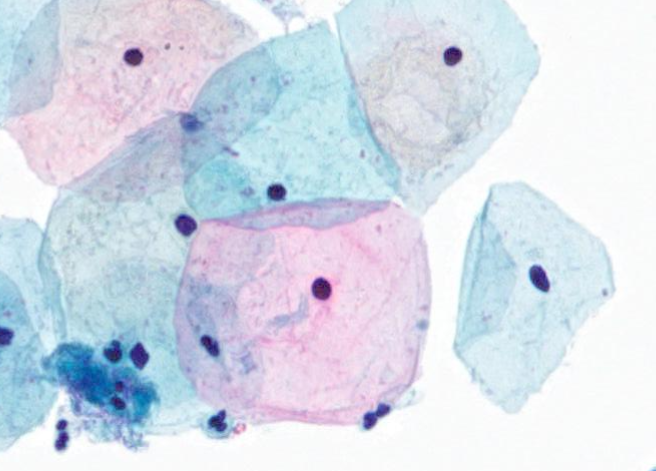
Gynecologic cytology (Pap test).
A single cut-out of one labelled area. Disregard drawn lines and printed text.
Finding: superficial squamous cell(s)
Category: normal cellular component